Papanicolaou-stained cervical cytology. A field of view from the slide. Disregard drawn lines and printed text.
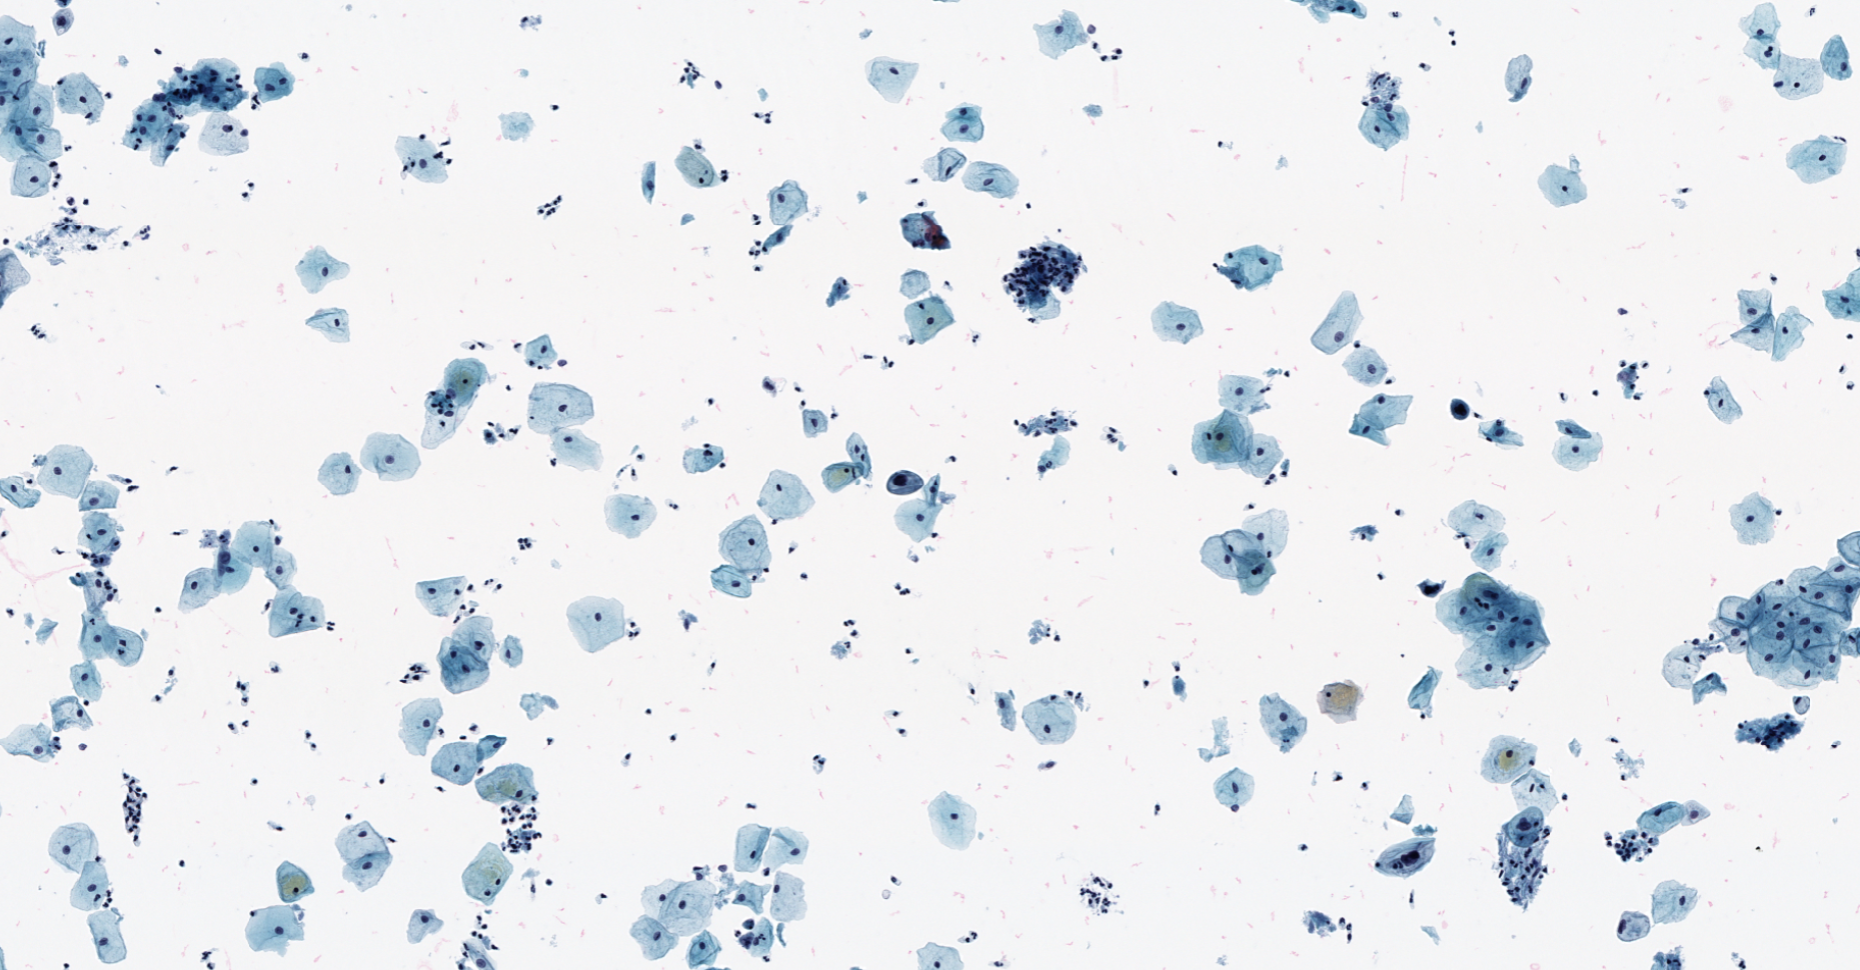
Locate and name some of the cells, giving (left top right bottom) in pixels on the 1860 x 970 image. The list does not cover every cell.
1. Atypical squamous cells, cannot exclude HSIL (ASC-H): (865 449 948 536)
2. Atypical squamous cells, cannot exclude HSIL (ASC-H): (1347 814 1454 887)
3. Atypical squamous cells, cannot exclude HSIL (ASC-H): (1385 558 1465 630)
4. ASC-US: (1411 372 1488 459)